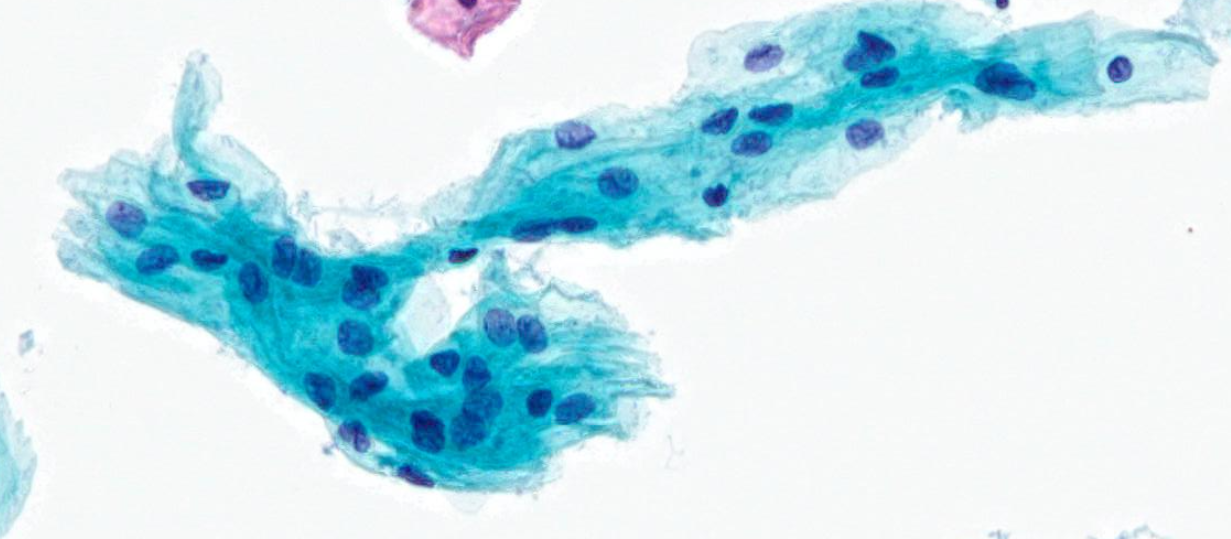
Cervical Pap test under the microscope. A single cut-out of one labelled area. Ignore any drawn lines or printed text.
Seen here: squamous cell(s) with repair (category: non-neoplastic finding).